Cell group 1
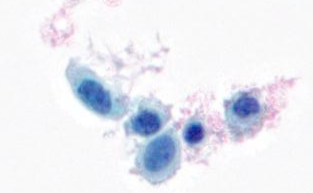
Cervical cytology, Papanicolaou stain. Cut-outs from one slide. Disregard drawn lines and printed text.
High-grade squamous intraepithelial lesion (HSIL).
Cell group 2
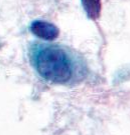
Read as high-grade squamous intraepithelial lesion (HSIL).
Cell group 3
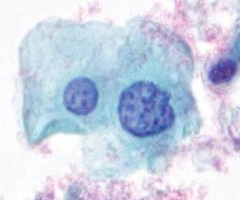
This shows low-grade squamous intraepithelial lesion (LSIL).